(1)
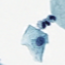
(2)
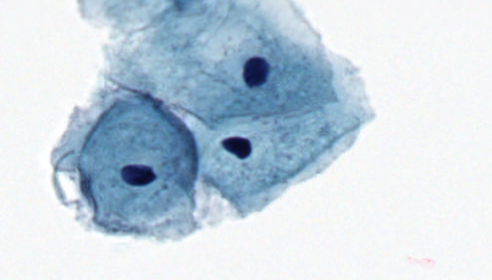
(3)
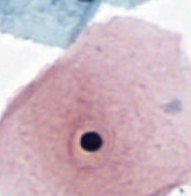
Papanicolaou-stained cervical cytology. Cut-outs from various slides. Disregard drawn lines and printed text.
Image 1: intermediate squamous cell(s)
Image 2: intermediate squamous cell(s)
Image 3: superficial squamous cell(s)